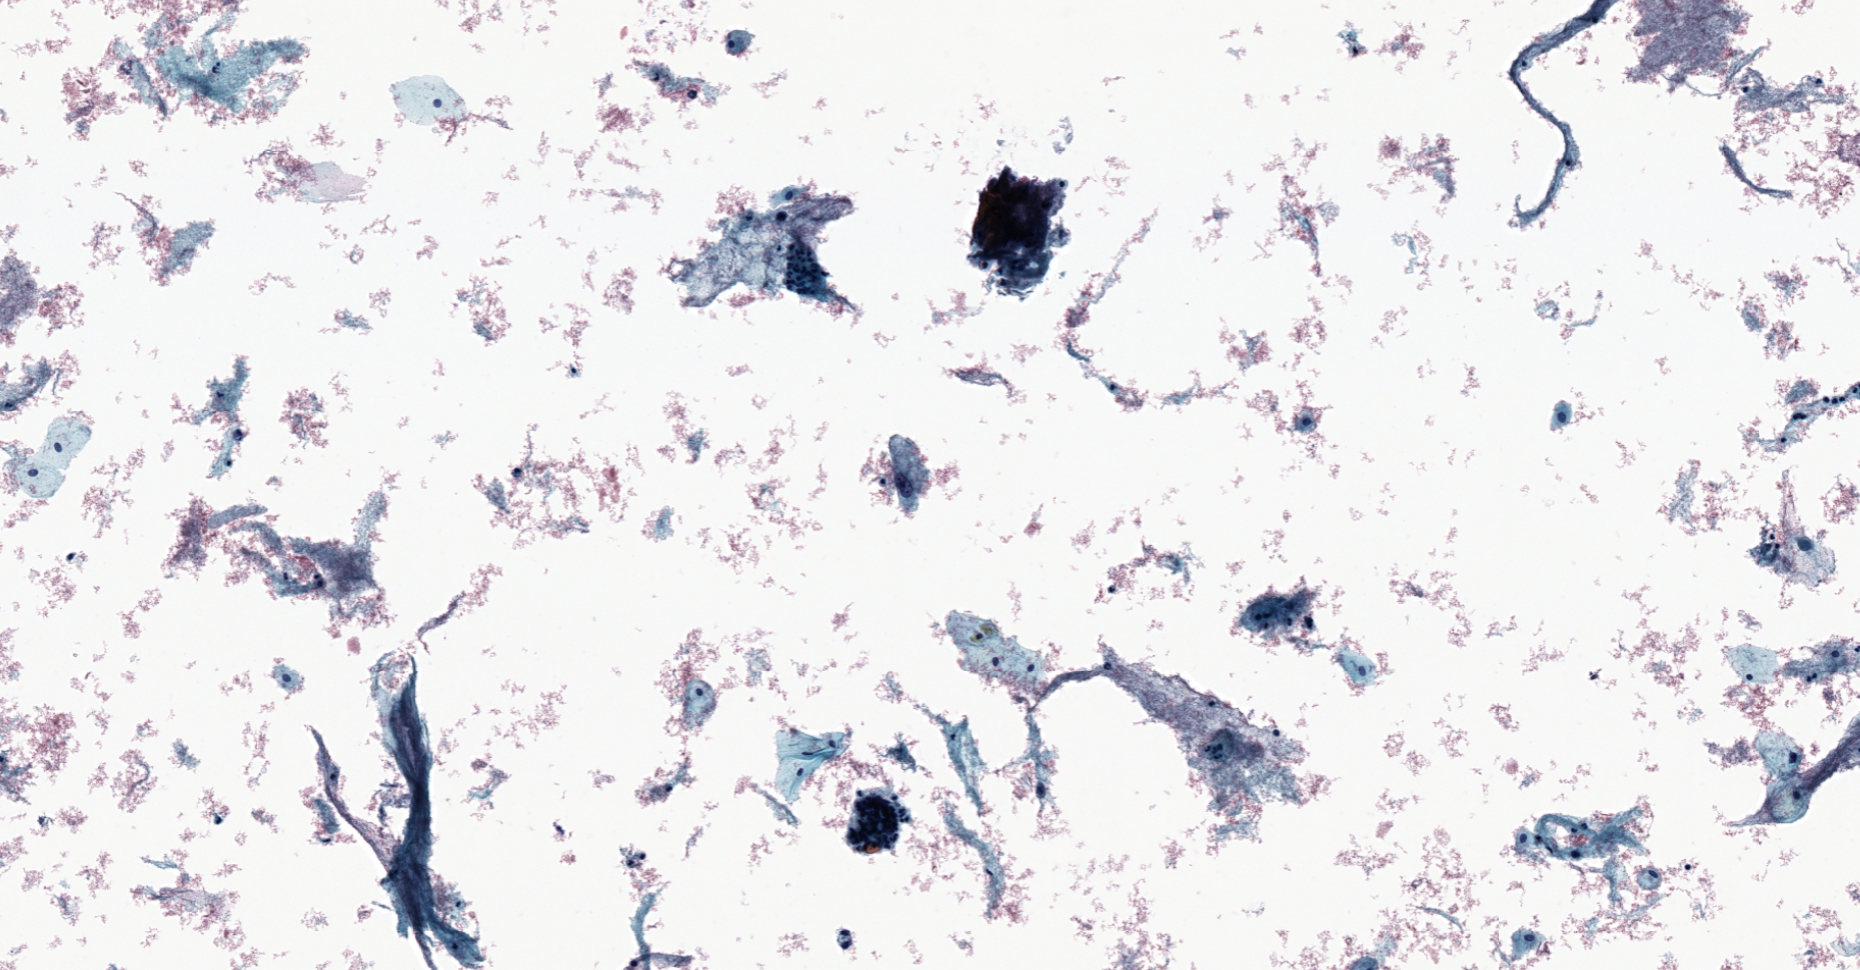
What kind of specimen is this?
Cervical cytology, Papanicolaou stain.
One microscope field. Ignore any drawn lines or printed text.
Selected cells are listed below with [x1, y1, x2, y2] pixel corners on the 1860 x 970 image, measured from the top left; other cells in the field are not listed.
1. Squamous metaplasia: [717, 17, 775, 70]
2. Squamous metaplasia: [1525, 377, 1599, 459]